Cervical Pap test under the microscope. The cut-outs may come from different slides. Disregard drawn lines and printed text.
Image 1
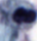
Polymorphonuclear neutrophil(s).
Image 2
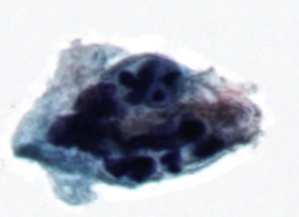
The finding here is ASC-H.